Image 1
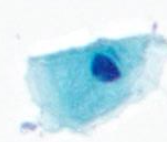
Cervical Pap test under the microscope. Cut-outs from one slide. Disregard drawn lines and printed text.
Superficial squamous cell(s).
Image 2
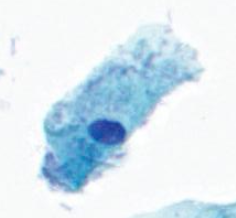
Gardnerella vaginalis. Category: organism.